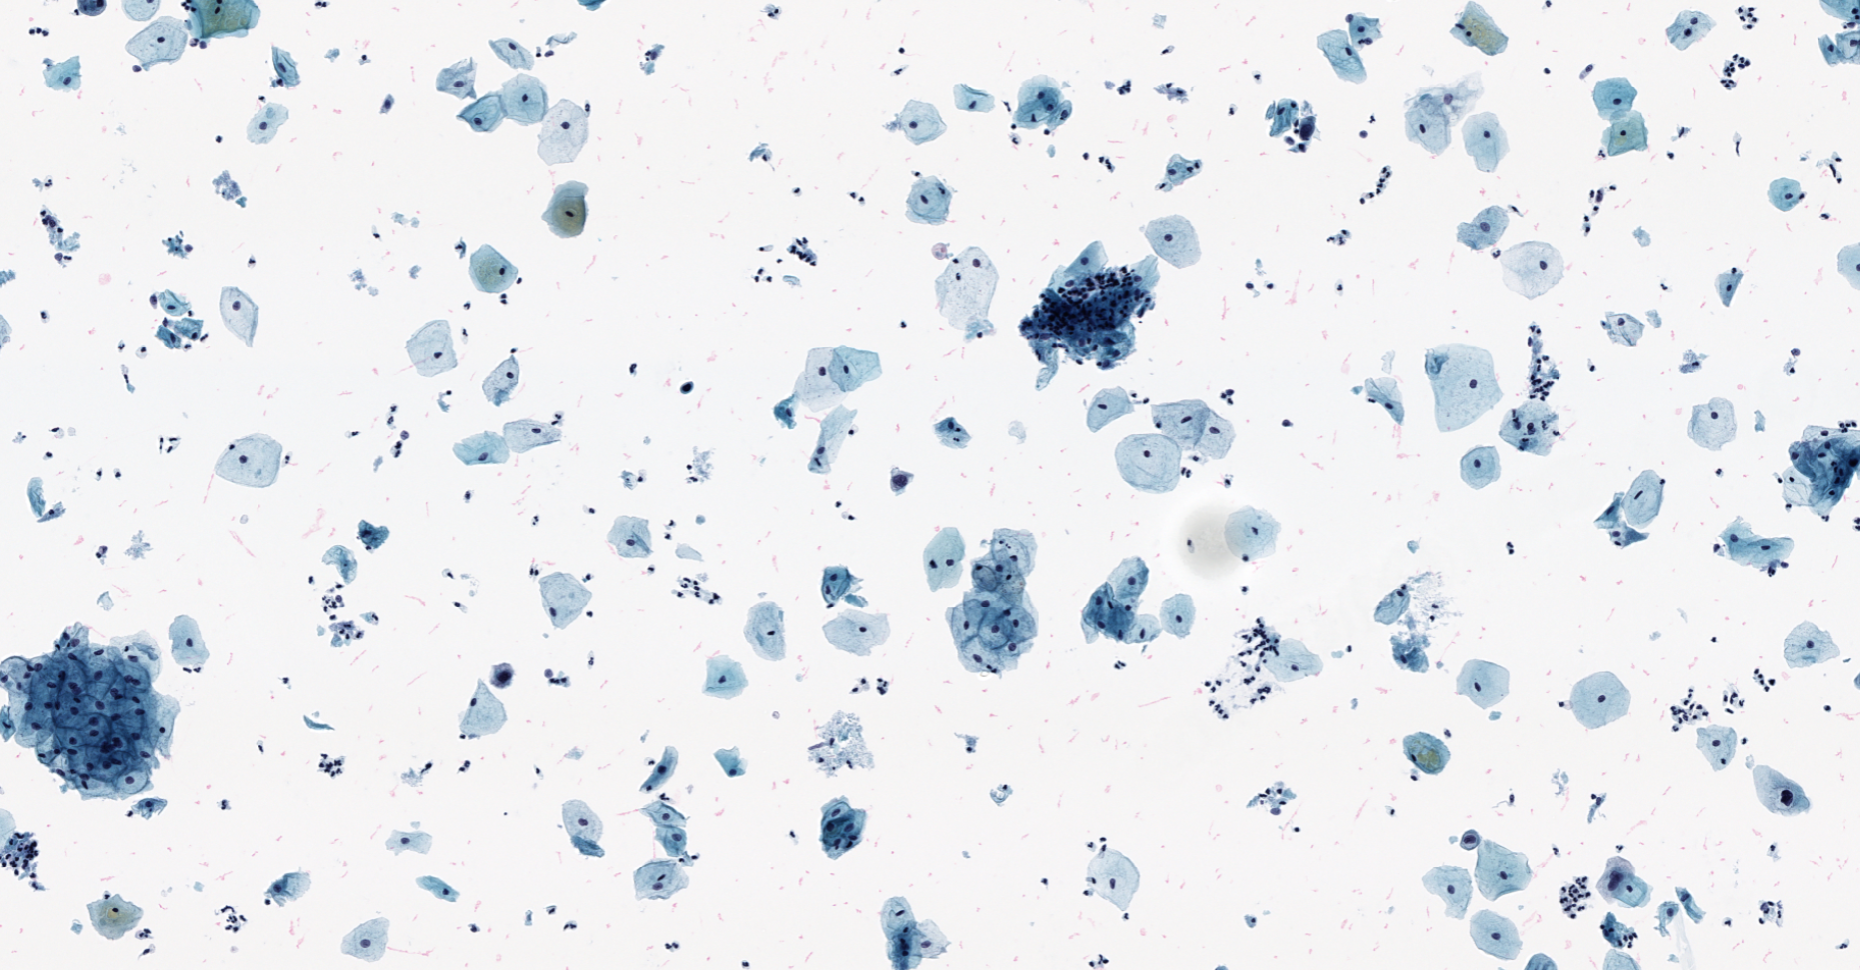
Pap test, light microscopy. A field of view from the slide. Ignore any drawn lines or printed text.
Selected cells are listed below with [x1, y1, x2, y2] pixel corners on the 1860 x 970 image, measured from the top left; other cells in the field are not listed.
- [460, 645, 542, 700]: atypical squamous cells, cannot exclude HSIL (ASC-H)
- [663, 370, 724, 419]: ASC-US
- [859, 449, 933, 532]: atypical squamous cells, cannot exclude HSIL (ASC-H)